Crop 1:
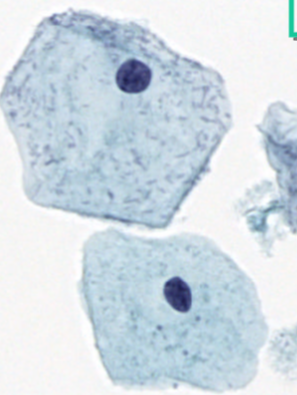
Pap test, light microscopy.
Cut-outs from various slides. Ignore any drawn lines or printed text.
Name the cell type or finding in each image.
Interpretation: intermediate squamous cell(s).
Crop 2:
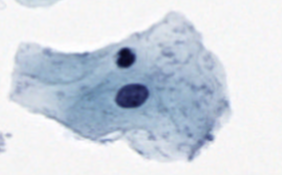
The finding here is superficial squamous cell(s).
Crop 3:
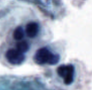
Read as neutrophil(s).
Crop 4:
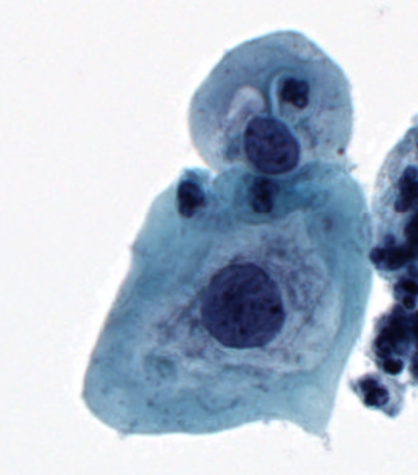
This shows low-grade squamous intraepithelial lesion (LSIL).
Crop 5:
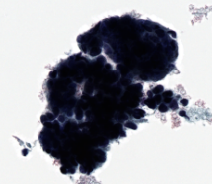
The finding here is HSIL.